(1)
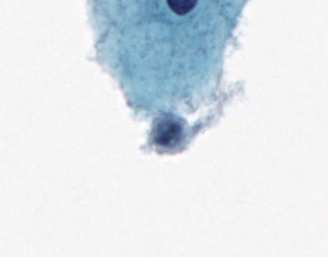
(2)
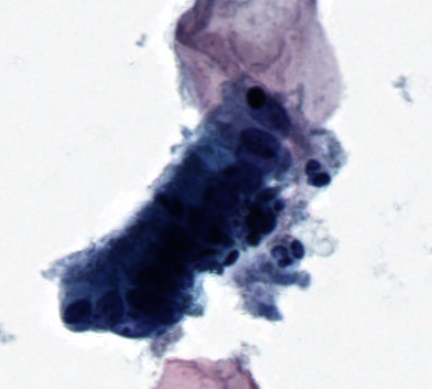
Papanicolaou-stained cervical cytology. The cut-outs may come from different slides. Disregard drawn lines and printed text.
Image 1: Trichomonas vaginalis
Image 2: endocervical cell(s)